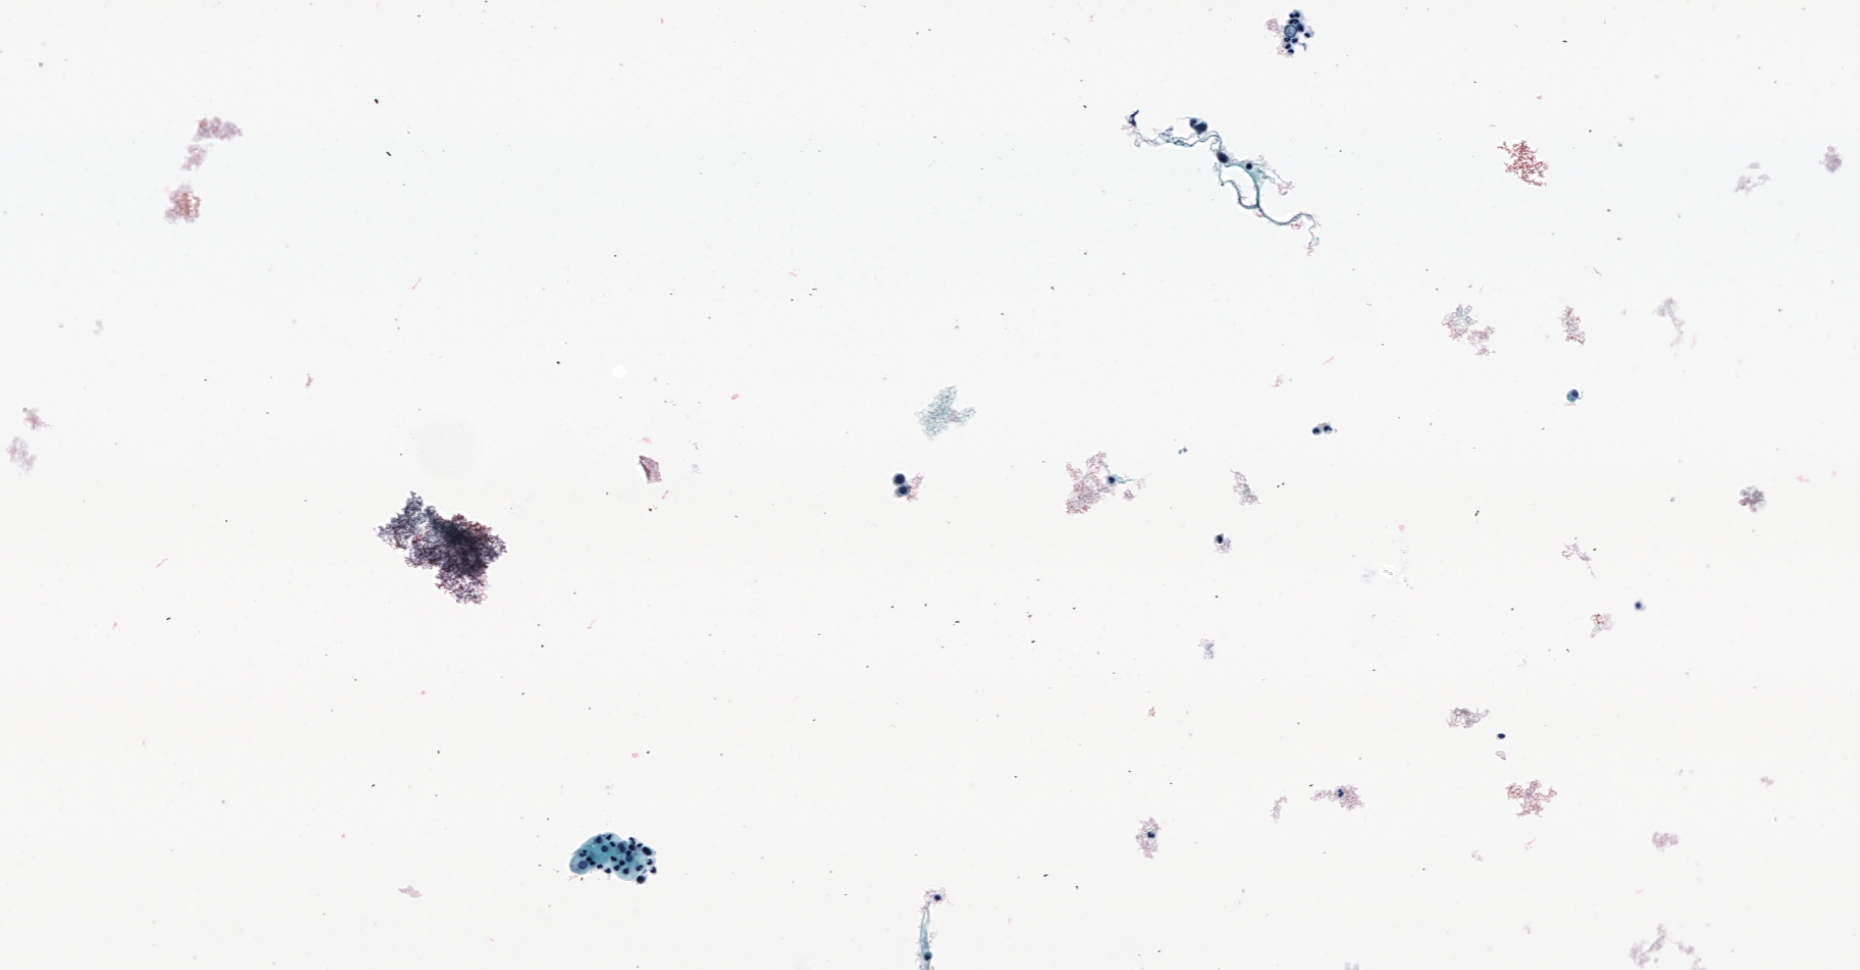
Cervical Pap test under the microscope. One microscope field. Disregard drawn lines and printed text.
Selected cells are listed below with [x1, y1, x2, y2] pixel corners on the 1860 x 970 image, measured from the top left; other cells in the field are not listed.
- [839, 421, 968, 559]: atypical squamous cells, cannot exclude HSIL (ASC-H)